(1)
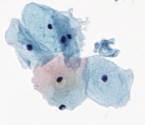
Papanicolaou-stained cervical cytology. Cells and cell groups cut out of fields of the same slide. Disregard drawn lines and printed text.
Finding: superficial squamous cell(s)
Category: normal cellular component
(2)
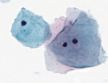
Finding: superficial squamous cell(s)
Category: normal cellular component
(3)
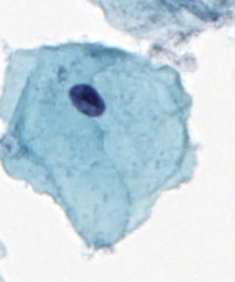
Finding: intermediate squamous cell(s)
Category: normal cellular component
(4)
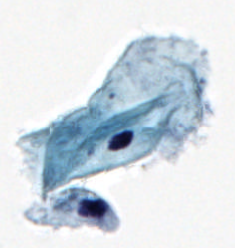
Finding: superficial squamous cell(s)
Category: normal cellular component
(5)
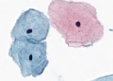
Finding: superficial squamous cell(s)
Category: normal cellular component